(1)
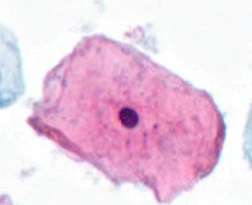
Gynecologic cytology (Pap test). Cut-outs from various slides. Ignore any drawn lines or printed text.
Finding: superficial squamous cell(s)
Category: normal cellular component
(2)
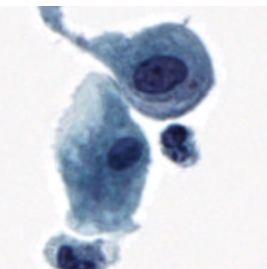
Finding: squamous metaplasia
Category: non-neoplastic finding
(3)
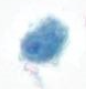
Finding: Trichomonas vaginalis
Category: organism